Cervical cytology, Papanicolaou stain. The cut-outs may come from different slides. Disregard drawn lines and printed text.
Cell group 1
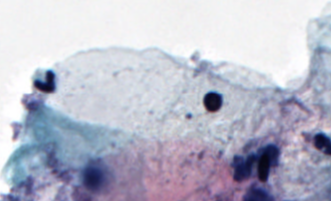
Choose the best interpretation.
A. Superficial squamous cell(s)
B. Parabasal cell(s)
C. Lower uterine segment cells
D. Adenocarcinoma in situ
A. Superficial squamous cell(s)
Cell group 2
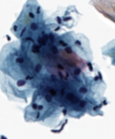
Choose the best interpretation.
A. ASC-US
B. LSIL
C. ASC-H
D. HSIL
A. ASC-US